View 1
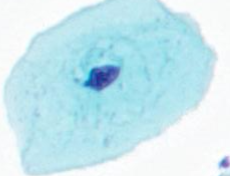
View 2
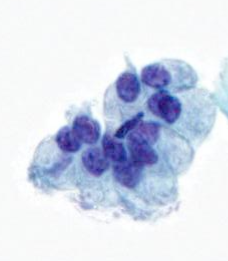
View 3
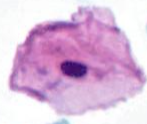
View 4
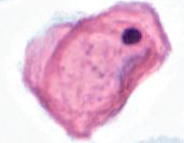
Cervical Pap test under the microscope.
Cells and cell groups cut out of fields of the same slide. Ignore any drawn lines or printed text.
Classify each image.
View 1: intermediate squamous cell(s)
View 2: endocervical cell(s)
View 3: superficial squamous cell(s)
View 4: superficial squamous cell(s)